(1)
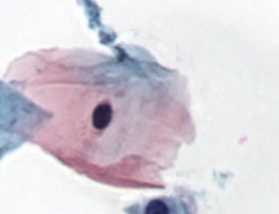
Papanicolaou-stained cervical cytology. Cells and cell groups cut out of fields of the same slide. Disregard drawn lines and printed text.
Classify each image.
Interpretation: superficial squamous cell(s).
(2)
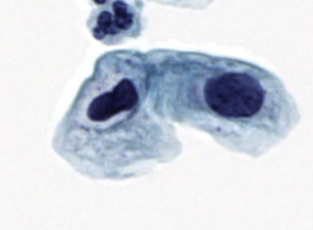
LSIL.
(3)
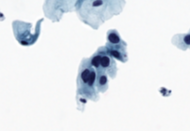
ASC-H.
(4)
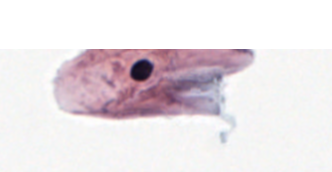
Superficial squamous cell(s).
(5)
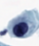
Read as LSIL.